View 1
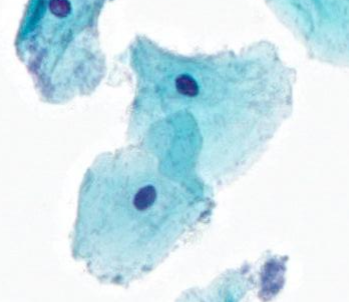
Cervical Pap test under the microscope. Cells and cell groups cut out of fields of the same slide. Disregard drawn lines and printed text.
{"finding": "intermediate squamous cell(s)", "category": "normal cellular component"}
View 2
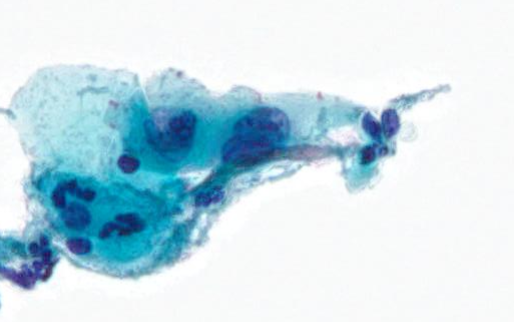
{"finding": "ASC-US", "category": "epithelial cell abnormality, squamous"}
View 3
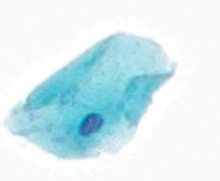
{"finding": "intermediate squamous cell(s)", "category": "normal cellular component"}
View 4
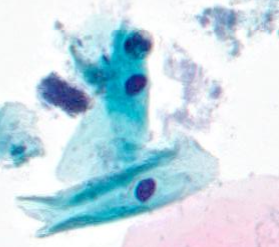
{"finding": "superficial squamous cell(s)", "category": "normal cellular component"}